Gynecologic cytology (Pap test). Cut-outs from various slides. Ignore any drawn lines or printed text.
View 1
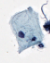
Seen here: intermediate squamous cell(s) (category: normal cellular component).
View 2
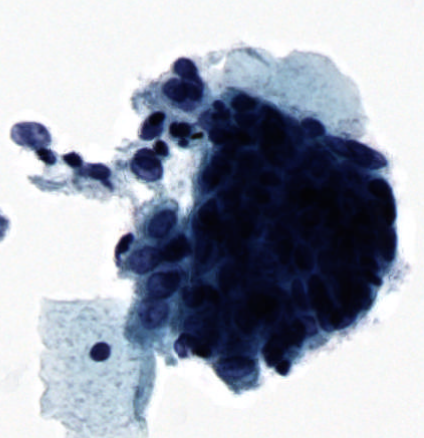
This shows high-grade squamous intraepithelial lesion (HSIL).
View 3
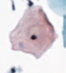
Interpretation: superficial squamous cell(s).
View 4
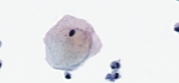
This shows superficial squamous cell(s).